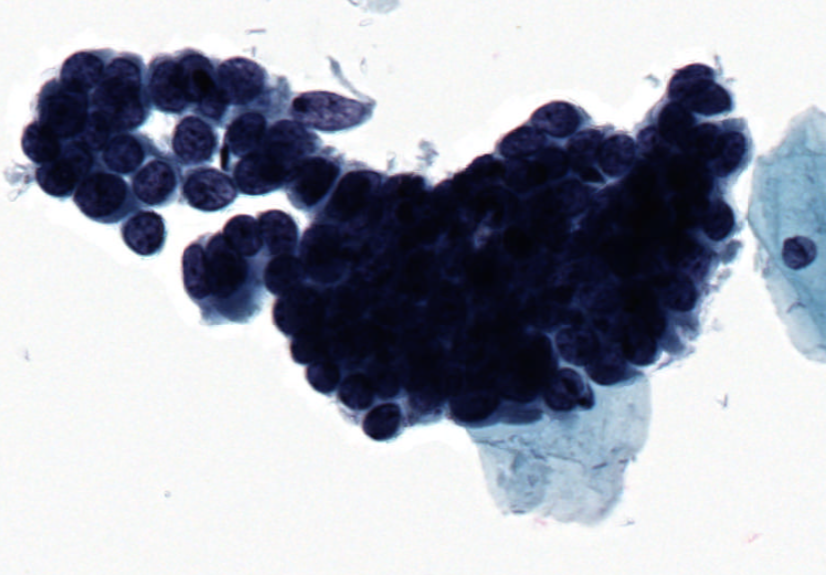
Cervical cytology, Papanicolaou stain.
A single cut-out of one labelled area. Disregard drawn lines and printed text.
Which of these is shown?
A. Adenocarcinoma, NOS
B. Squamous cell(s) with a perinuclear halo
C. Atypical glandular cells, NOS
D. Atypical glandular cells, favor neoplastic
A. Adenocarcinoma, NOS